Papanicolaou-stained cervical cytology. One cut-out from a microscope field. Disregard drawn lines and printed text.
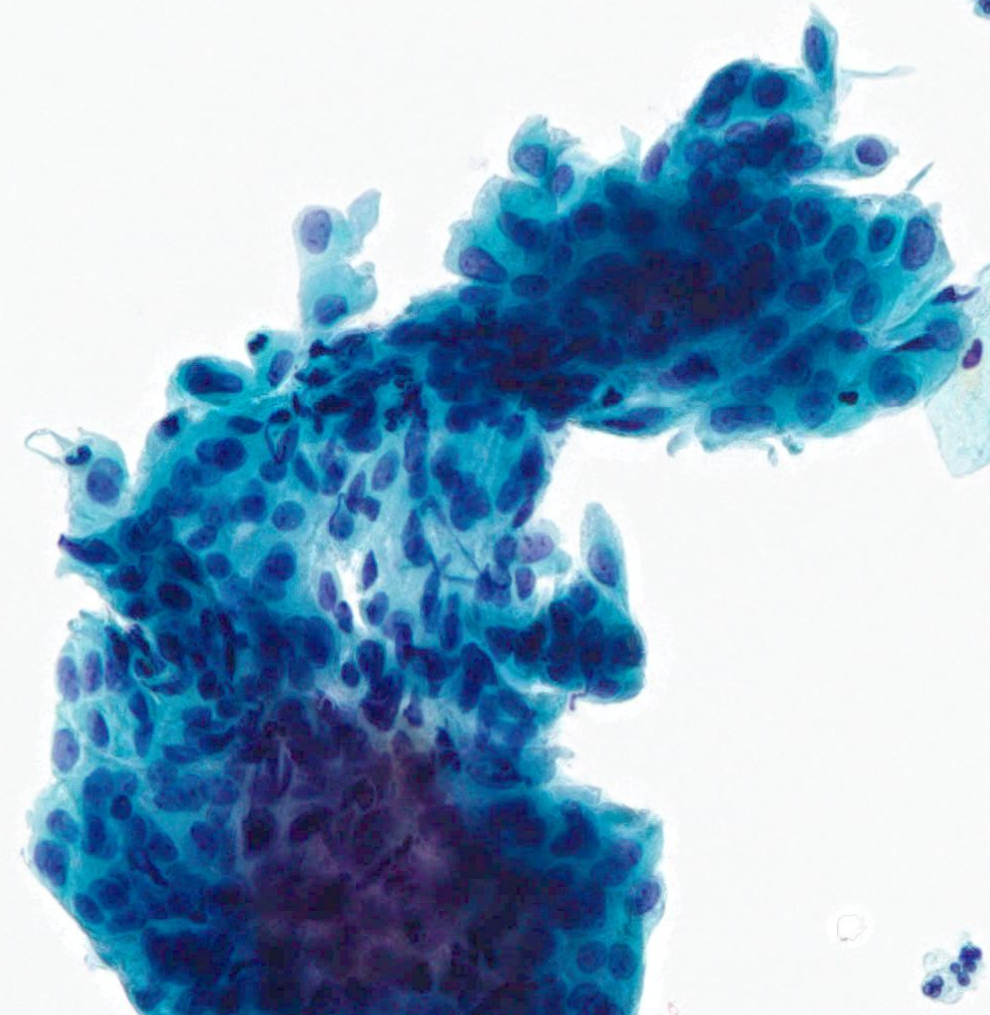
Squamous metaplasia.